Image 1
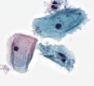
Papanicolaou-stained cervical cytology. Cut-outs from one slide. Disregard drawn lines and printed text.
This shows superficial squamous cell(s).
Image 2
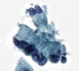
Interpretation: endocervical cell(s).